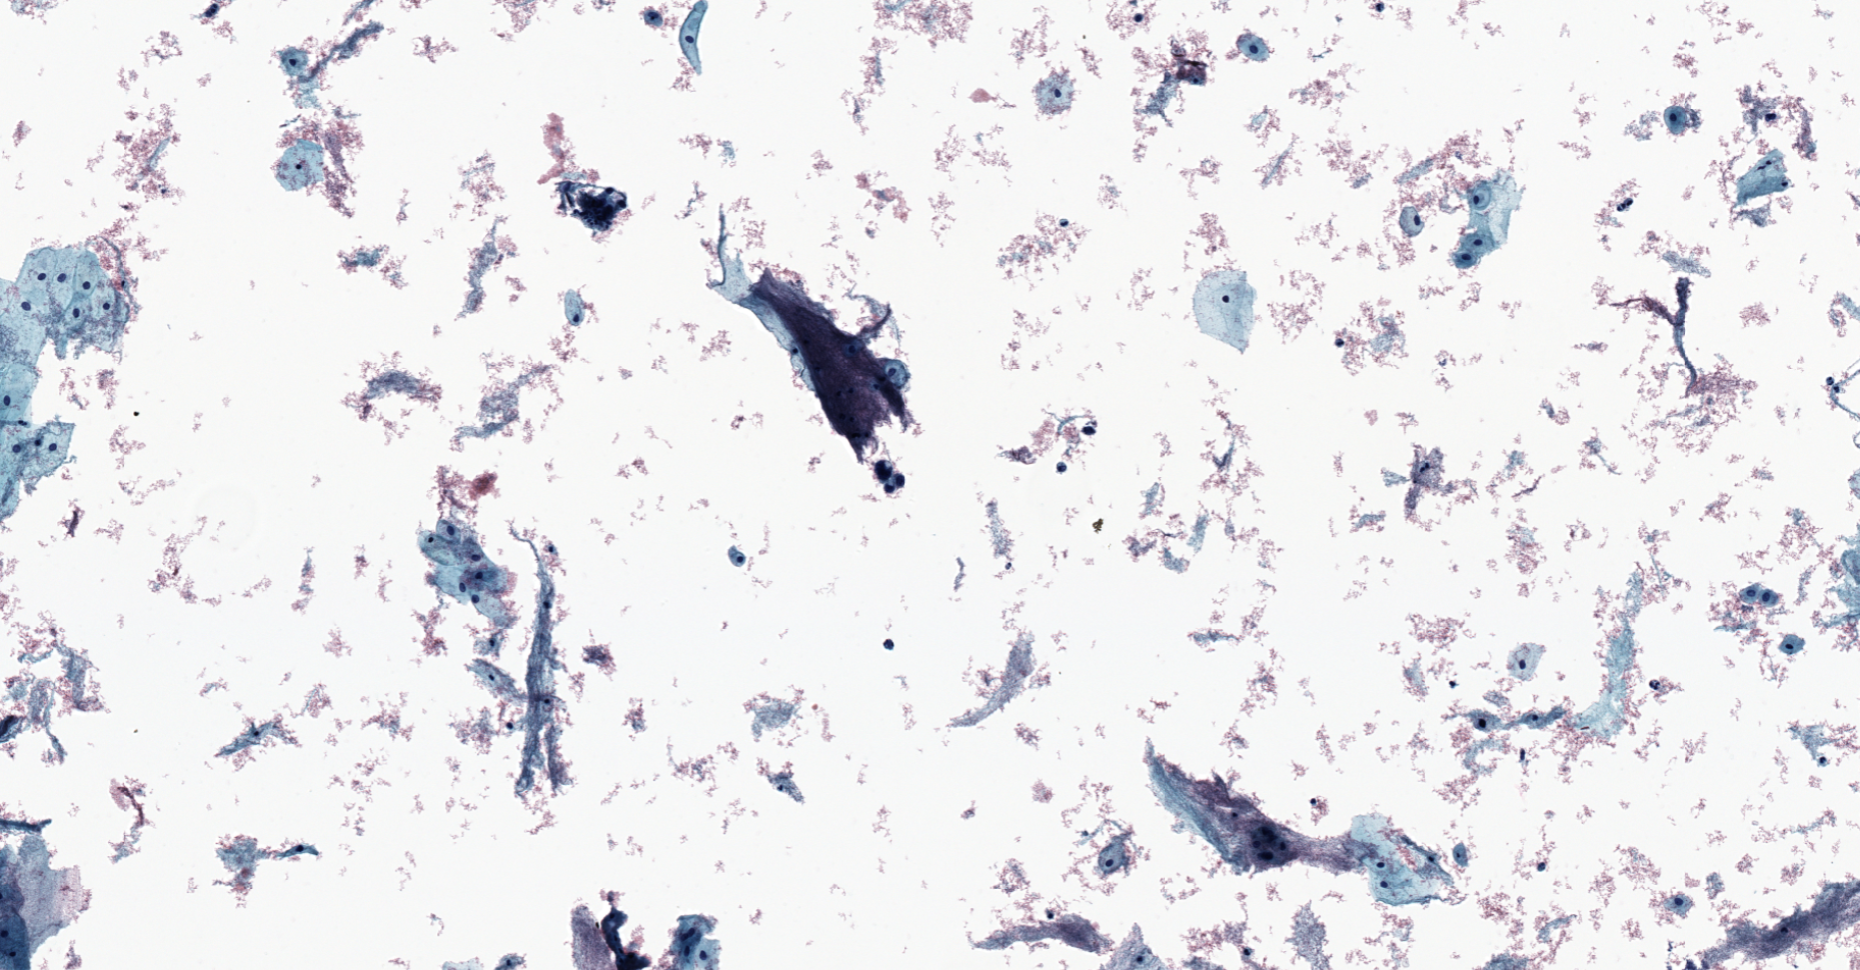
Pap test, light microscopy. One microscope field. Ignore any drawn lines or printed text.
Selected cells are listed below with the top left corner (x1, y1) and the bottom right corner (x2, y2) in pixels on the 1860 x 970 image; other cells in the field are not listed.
Squamous metaplasia at x1=624, y1=4, x2=674, y2=45
Squamous metaplasia at x1=1231, y1=17, x2=1281, y2=67
Squamous metaplasia at x1=1440, y1=832, x2=1492, y2=879
Squamous metaplasia at x1=1652, y1=89, x2=1709, y2=146
Squamous metaplasia at x1=1728, y1=569, x2=1804, y2=621
Squamous metaplasia at x1=1777, y1=627, x2=1824, y2=673